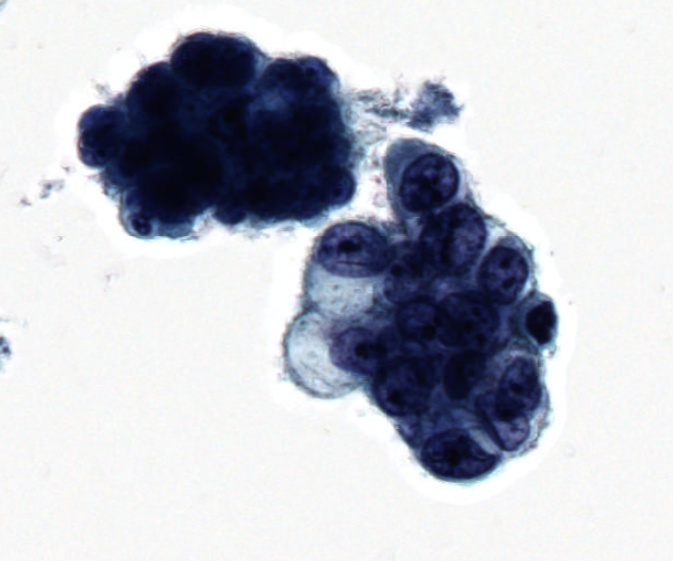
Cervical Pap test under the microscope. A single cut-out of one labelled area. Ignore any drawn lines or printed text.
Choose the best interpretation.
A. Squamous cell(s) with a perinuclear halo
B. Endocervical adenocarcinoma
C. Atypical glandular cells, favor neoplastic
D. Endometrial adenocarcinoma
C. Atypical glandular cells, favor neoplastic